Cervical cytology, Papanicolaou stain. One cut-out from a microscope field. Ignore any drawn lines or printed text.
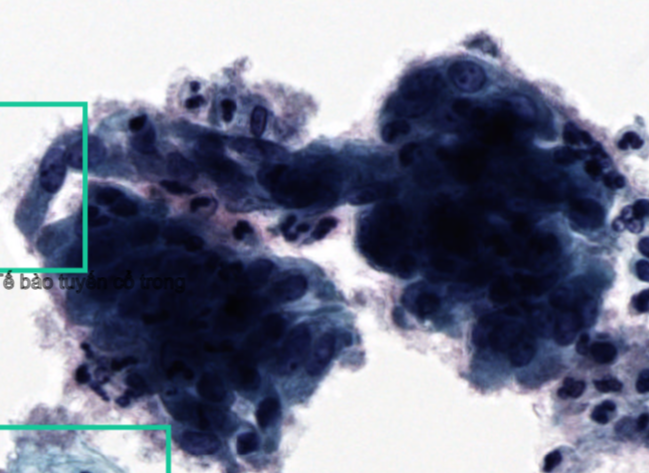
The finding here is endocervical glandular cell(s).